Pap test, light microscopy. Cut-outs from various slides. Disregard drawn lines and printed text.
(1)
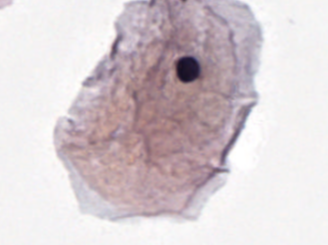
{"finding": "superficial squamous cell(s)", "category": "normal cellular component"}
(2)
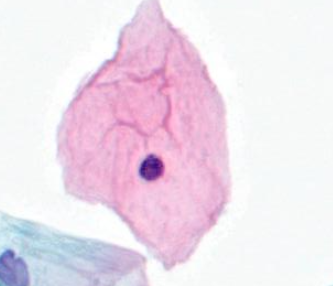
{"finding": "superficial squamous cell(s)", "category": "normal cellular component"}
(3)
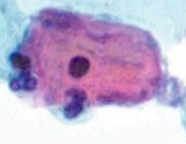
{"finding": "superficial squamous cell(s)", "category": "normal cellular component"}
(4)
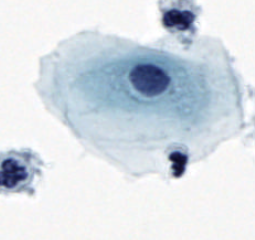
{"finding": "intermediate squamous cell(s)", "category": "normal cellular component"}
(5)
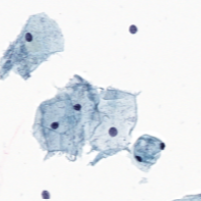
{"finding": "intermediate squamous cell(s)", "category": "normal cellular component"}
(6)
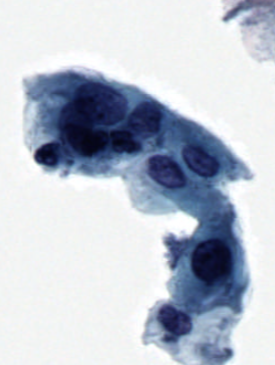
{"finding": "ASC-H", "category": "epithelial cell abnormality, squamous"}
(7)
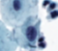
{"finding": "intermediate squamous cell(s)", "category": "normal cellular component"}
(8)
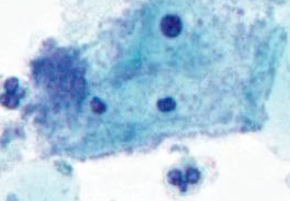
{"finding": "Gardnerella vaginalis", "category": "organism"}